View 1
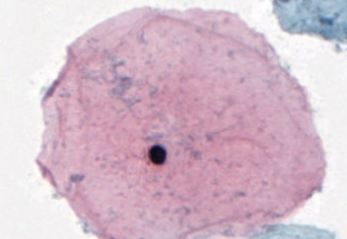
Pap test, light microscopy.
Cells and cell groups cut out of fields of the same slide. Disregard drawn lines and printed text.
Superficial squamous cell(s).
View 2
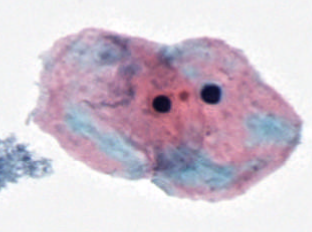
Superficial squamous cell(s). Category: normal cellular component.
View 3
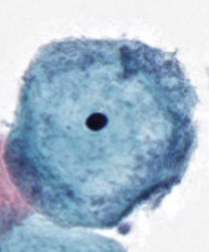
Superficial squamous cell(s). Category: normal cellular component.
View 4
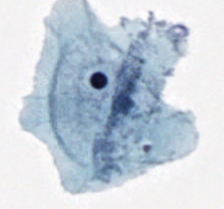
The finding here is superficial squamous cell(s).
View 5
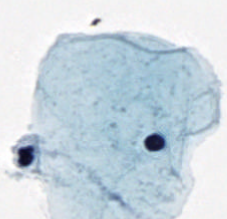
Superficial squamous cell(s).
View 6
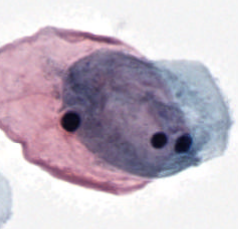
The finding here is superficial squamous cell(s).
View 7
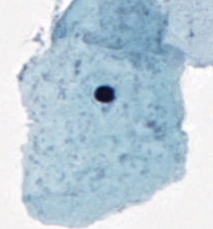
Seen here: superficial squamous cell(s) (category: normal cellular component).
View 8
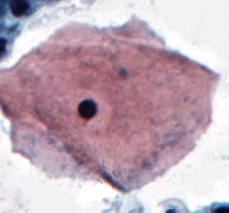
Read as superficial squamous cell(s).